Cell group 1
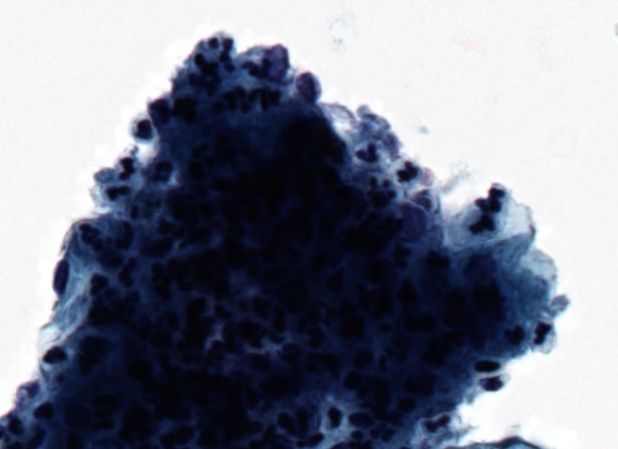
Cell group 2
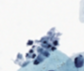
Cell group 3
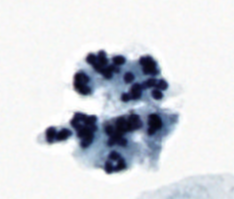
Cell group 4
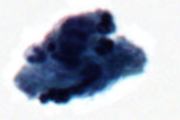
Gynecologic cytology (Pap test).
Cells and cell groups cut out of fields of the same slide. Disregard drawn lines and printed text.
Cell group 1: neutrophil(s)
Cell group 2: neutrophil(s)
Cell group 3: neutrophil(s)
Cell group 4: neutrophil(s)